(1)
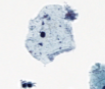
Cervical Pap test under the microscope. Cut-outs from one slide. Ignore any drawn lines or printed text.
Finding: superficial squamous cell(s)
Category: normal cellular component
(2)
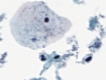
Finding: intermediate squamous cell(s)
Category: normal cellular component
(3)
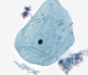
Finding: intermediate squamous cell(s)
Category: normal cellular component
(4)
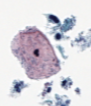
Finding: superficial squamous cell(s)
Category: normal cellular component
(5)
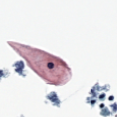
Finding: superficial squamous cell(s)
Category: normal cellular component